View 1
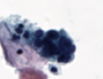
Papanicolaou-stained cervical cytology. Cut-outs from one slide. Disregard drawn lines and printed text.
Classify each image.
The finding here is adenocarcinoma in situ (AIS).
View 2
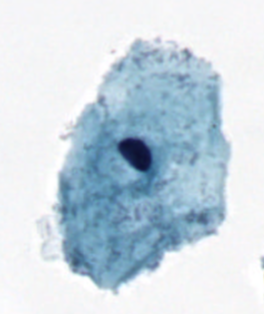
This shows superficial squamous cell(s).
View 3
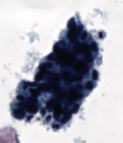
Adenocarcinoma in situ (AIS).
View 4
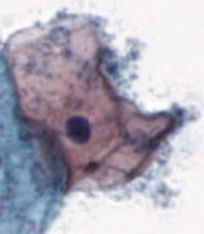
Superficial squamous cell(s). Category: normal cellular component.
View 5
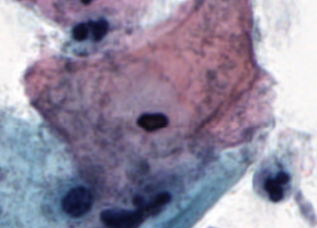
Interpretation: superficial squamous cell(s).
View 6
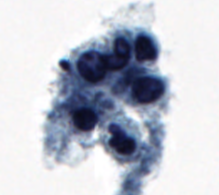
The finding here is adenocarcinoma in situ (AIS).